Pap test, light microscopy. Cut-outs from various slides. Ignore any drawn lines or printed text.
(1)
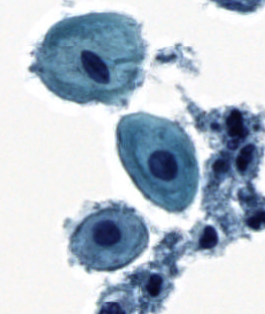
Interpretation: squamous metaplasia.
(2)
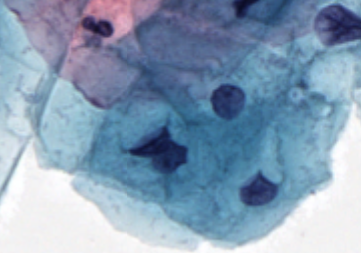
Interpretation: intermediate squamous cell(s).
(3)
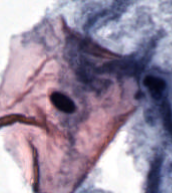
Seen here: superficial squamous cell(s) (category: normal cellular component).
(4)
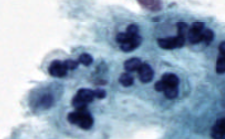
Interpretation: neutrophil(s).
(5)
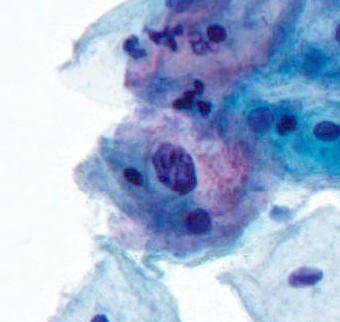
Interpretation: low-grade squamous intraepithelial lesion (LSIL).